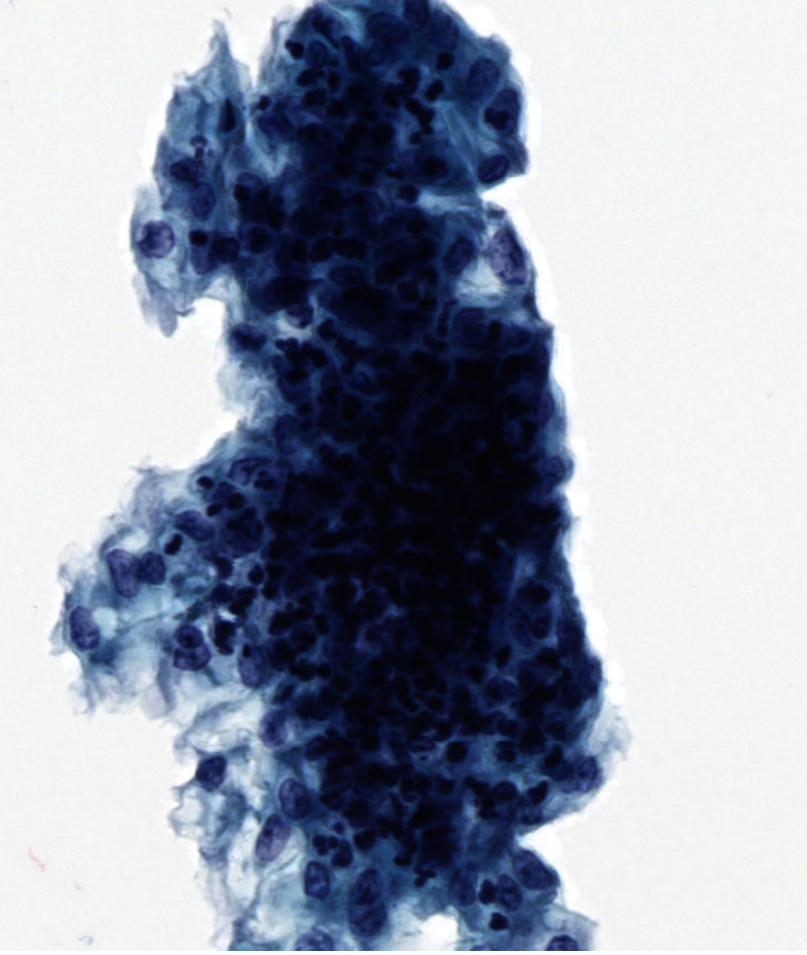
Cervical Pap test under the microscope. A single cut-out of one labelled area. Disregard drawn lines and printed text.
Intermediate squamous cell(s).